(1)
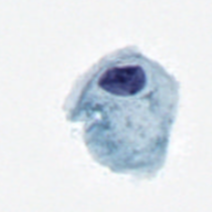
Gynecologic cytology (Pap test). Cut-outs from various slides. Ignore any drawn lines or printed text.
The finding here is intermediate squamous cell(s).
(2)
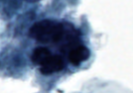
Interpretation: neutrophil(s).
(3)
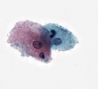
Read as intermediate squamous cell(s).
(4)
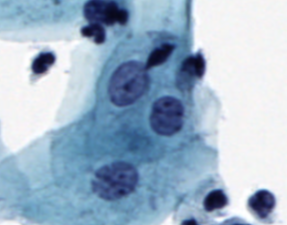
This shows intermediate squamous cell(s).